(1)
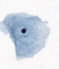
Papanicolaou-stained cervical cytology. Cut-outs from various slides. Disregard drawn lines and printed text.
Finding: superficial squamous cell(s)
Category: normal cellular component
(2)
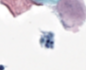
Finding: Trichomonas vaginalis
Category: organism
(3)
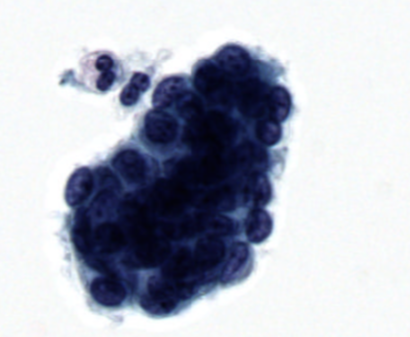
Finding: endometrial cells
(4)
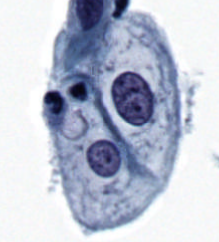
Finding: LSIL
Category: epithelial cell abnormality, squamous
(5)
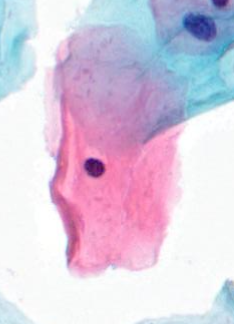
Finding: superficial squamous cell(s)
Category: normal cellular component